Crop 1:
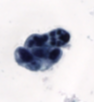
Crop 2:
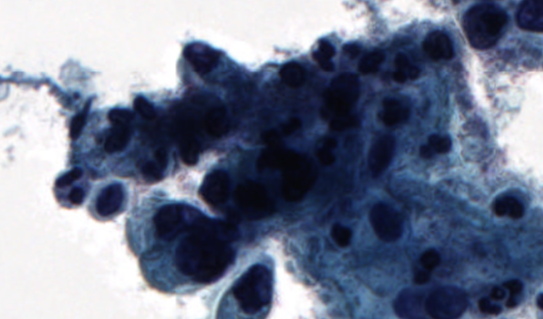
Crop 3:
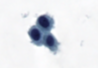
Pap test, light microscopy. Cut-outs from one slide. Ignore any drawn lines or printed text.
Crop 1: adenocarcinoma in situ (AIS)
Crop 2: adenocarcinoma in situ (AIS)
Crop 3: squamous metaplasia